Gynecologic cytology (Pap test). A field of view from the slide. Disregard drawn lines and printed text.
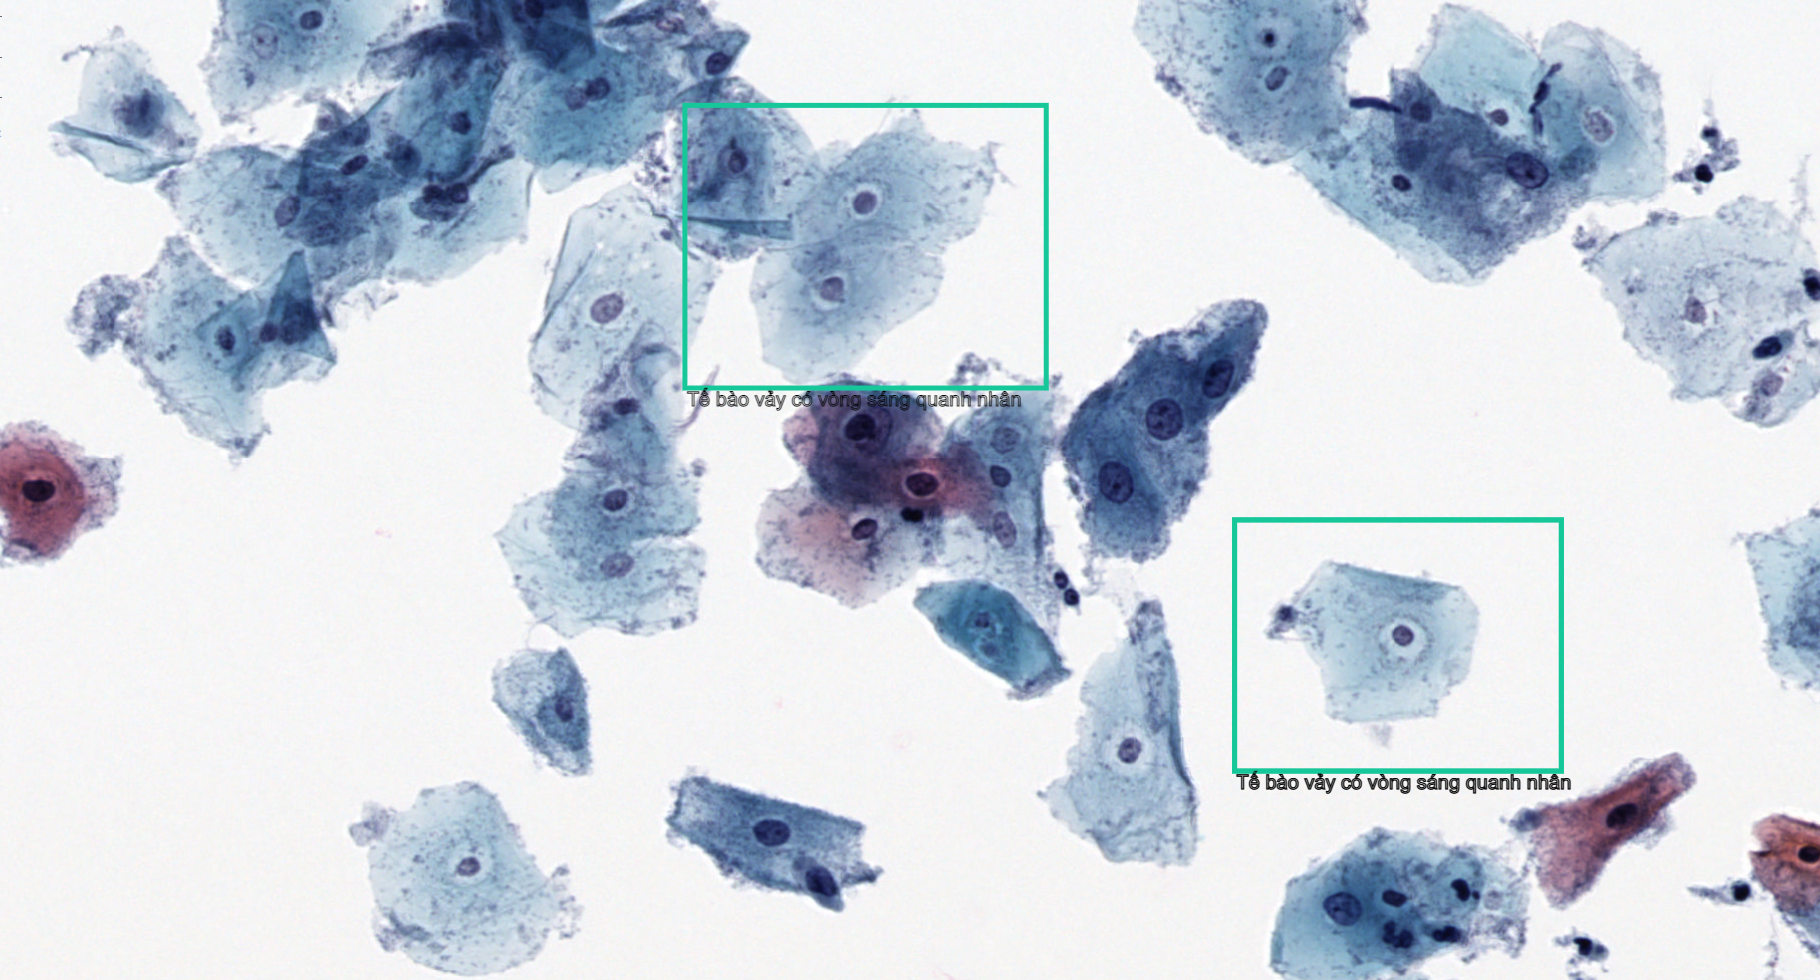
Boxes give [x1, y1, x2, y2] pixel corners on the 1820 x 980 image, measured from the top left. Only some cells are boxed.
Squamous cell(s) with a perinuclear halo at [685, 105, 1046, 388]
Squamous cell(s) with a perinuclear halo at [1235, 520, 1561, 771]